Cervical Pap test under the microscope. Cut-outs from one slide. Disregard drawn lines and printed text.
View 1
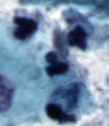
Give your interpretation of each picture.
This shows polymorphonuclear neutrophil(s).
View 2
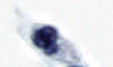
Read as polymorphonuclear neutrophil(s).
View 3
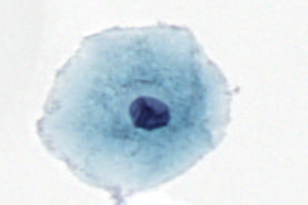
Seen here: intermediate squamous cell(s) (category: normal cellular component).
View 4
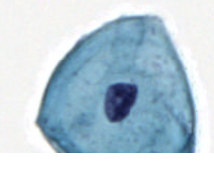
ASC-US.
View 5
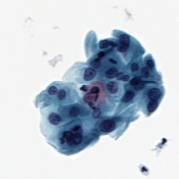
Read as ASC-US.
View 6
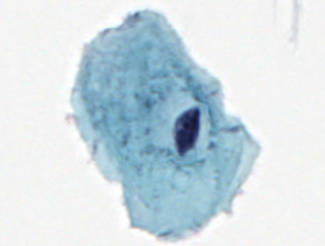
Read as intermediate squamous cell(s).